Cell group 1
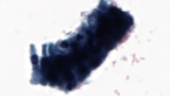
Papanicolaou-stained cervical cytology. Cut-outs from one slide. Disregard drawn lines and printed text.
Read as endocervical cell(s).
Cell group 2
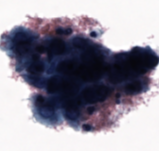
Read as cellular changes consistent with herpes simplex virus.
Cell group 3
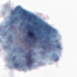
Shift in flora suggestive of bacterial vaginosis. Category: organism.
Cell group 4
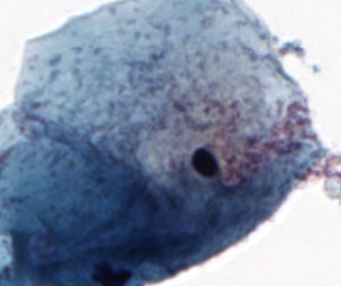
This shows superficial squamous cell(s).
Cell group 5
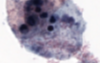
Shift in flora suggestive of bacterial vaginosis.
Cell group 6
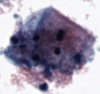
Interpretation: shift in flora suggestive of bacterial vaginosis.
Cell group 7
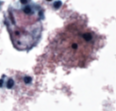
This shows shift in flora suggestive of bacterial vaginosis.
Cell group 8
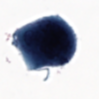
Cellular changes consistent with herpes simplex virus.